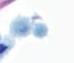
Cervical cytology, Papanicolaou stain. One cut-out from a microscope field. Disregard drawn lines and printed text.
Finding: Trichomonas vaginalis
Category: organism